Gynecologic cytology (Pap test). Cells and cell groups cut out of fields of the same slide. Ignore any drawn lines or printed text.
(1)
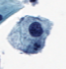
The finding here is atypical squamous cells of undetermined significance (ASC-US).
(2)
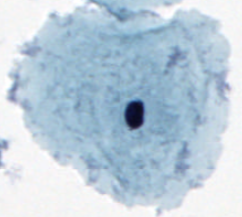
Superficial squamous cell(s). Category: normal cellular component.